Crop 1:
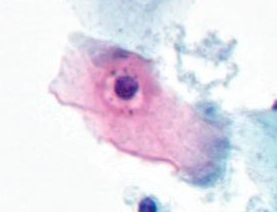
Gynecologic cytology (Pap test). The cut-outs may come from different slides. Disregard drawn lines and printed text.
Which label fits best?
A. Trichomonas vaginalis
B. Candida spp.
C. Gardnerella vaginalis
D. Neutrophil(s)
A. Trichomonas vaginalis
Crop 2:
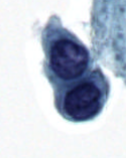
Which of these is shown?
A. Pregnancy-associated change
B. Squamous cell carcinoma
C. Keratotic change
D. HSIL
D. HSIL
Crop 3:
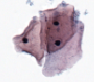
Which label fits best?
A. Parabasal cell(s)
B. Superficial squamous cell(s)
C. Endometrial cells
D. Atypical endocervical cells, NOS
B. Superficial squamous cell(s)